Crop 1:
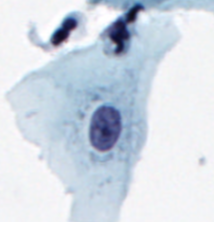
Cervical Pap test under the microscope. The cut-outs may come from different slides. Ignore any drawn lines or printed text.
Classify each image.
This shows intermediate squamous cell(s).
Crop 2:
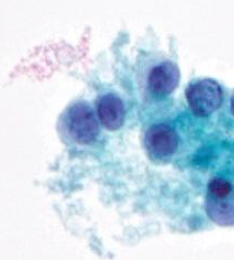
This shows endocervical adenocarcinoma.